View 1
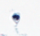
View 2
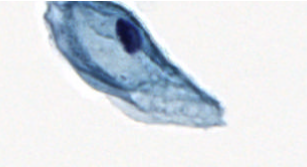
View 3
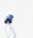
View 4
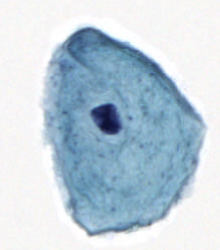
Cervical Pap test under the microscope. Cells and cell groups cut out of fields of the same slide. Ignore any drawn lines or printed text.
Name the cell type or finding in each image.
View 1: polymorphonuclear neutrophil(s)
View 2: intermediate squamous cell(s)
View 3: polymorphonuclear neutrophil(s)
View 4: intermediate squamous cell(s)